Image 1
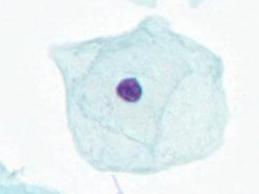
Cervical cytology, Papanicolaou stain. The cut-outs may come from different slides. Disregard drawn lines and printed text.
{"finding": "intermediate squamous cell(s)", "category": "normal cellular component"}
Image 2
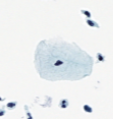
{"finding": "intermediate squamous cell(s)", "category": "normal cellular component"}
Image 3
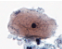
{"finding": "superficial squamous cell(s)", "category": "normal cellular component"}
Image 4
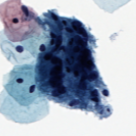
{"finding": "endocervical cell(s)", "category": "normal cellular component"}
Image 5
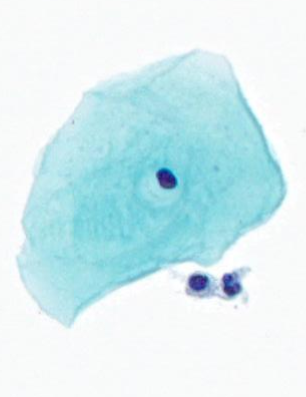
{"finding": "superficial squamous cell(s)", "category": "normal cellular component"}